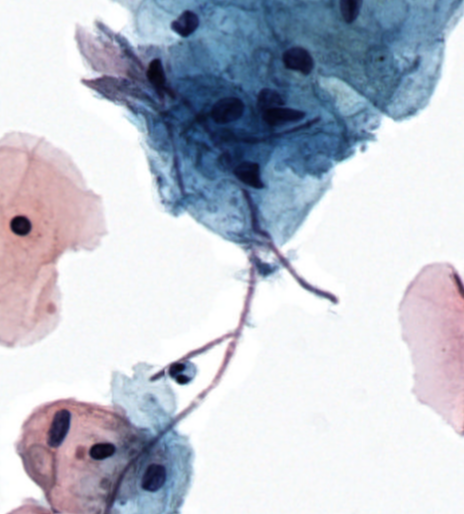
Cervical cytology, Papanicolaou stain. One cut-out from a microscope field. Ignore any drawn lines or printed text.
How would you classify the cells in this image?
The finding here is Candida spp.